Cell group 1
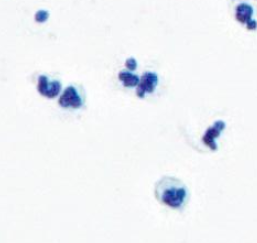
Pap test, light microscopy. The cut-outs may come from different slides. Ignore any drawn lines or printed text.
The finding here is polymorphonuclear neutrophil(s).
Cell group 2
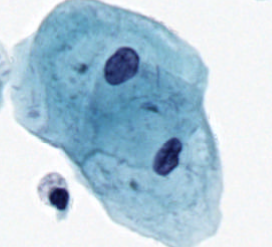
Intermediate squamous cell(s). Category: normal cellular component.
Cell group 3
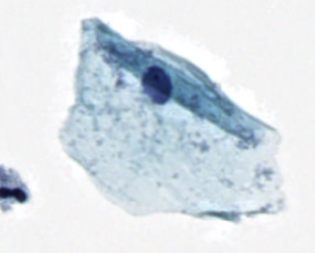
Read as intermediate squamous cell(s).
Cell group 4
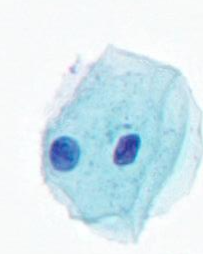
Interpretation: intermediate squamous cell(s).
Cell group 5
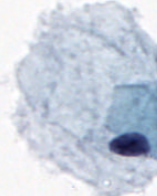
Superficial squamous cell(s). Category: normal cellular component.